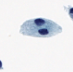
Gynecologic cytology (Pap test).
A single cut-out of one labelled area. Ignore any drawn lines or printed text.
Finding: parabasal cell(s)
Category: normal cellular component